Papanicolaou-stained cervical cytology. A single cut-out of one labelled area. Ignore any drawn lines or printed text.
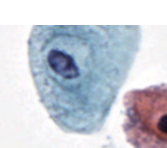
{"finding": "ASC-US", "category": "epithelial cell abnormality, squamous"}